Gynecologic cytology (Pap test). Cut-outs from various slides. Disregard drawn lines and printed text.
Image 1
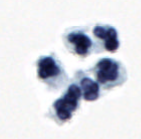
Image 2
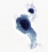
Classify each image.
Image 1: neutrophil(s)
Image 2: high-grade squamous intraepithelial lesion (HSIL)